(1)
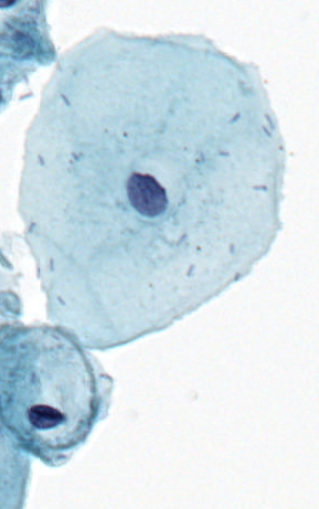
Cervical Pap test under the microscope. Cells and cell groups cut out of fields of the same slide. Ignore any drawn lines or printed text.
Finding: intermediate squamous cell(s)
Category: normal cellular component
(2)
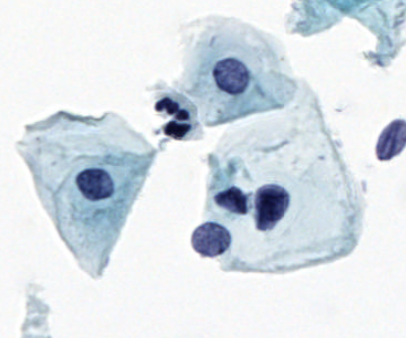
Finding: ASC-US
Category: epithelial cell abnormality, squamous
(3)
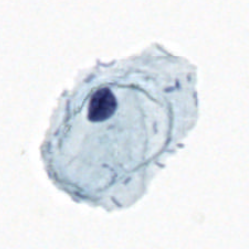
Finding: intermediate squamous cell(s)
Category: normal cellular component
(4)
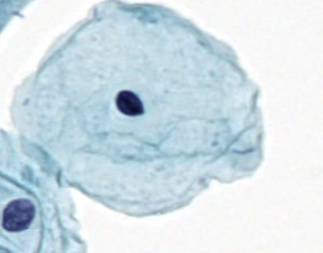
Finding: superficial squamous cell(s)
Category: normal cellular component
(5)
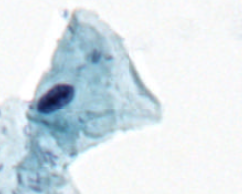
Finding: intermediate squamous cell(s)
Category: normal cellular component